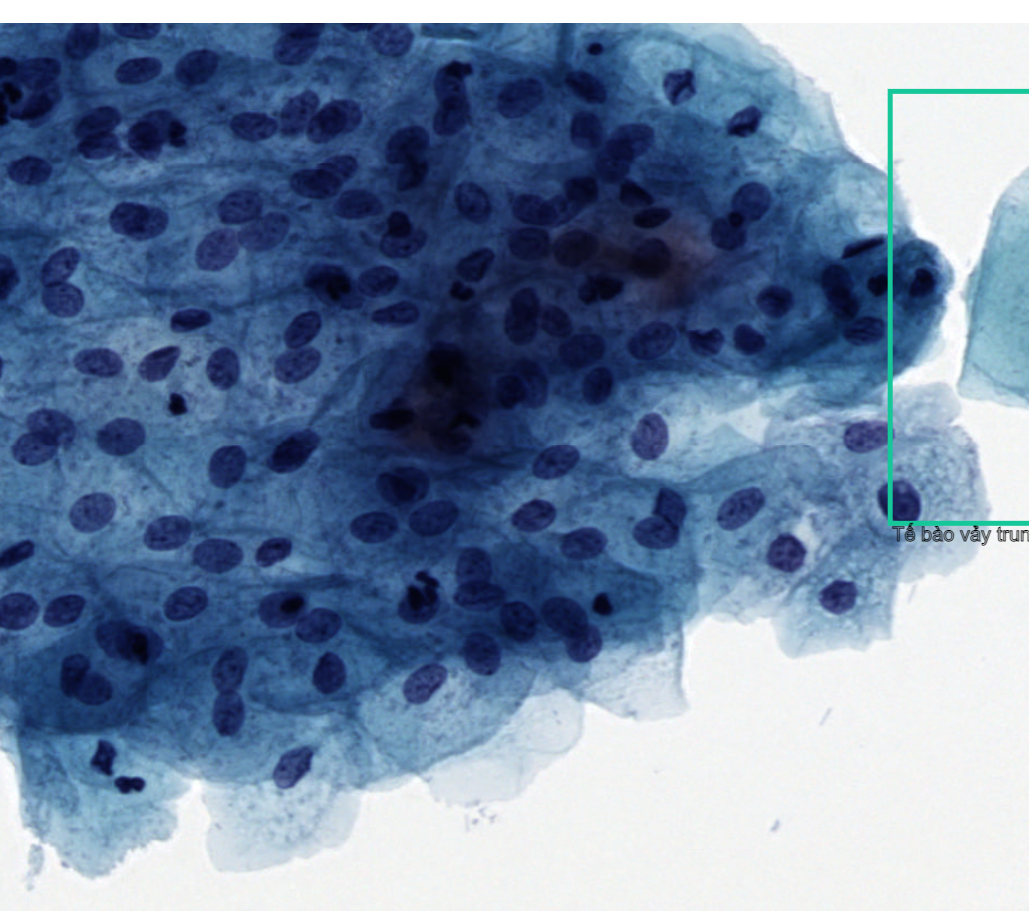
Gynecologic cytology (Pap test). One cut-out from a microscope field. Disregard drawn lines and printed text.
The finding here is intermediate squamous cell(s).